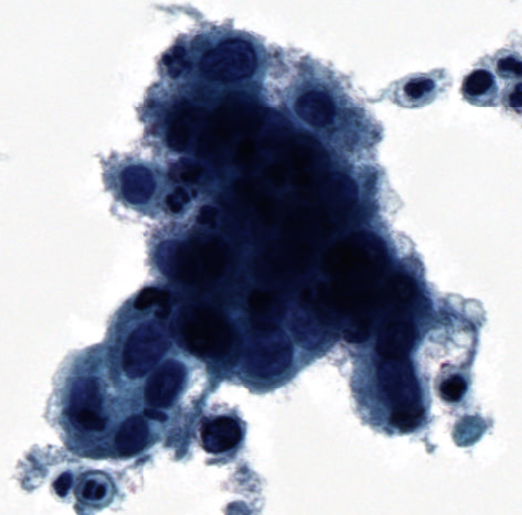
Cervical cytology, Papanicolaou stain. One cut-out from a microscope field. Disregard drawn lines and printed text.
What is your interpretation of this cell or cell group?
ASC-H.